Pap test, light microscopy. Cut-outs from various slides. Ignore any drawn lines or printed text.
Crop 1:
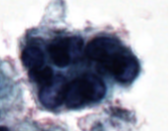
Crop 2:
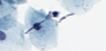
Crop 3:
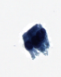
Crop 1: atypical endometrial cells, not otherwise specified
Crop 2: Candida spp.
Crop 3: endocervical cell(s)